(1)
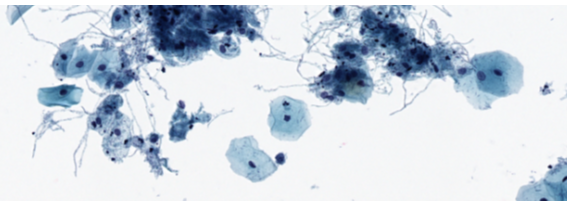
Pap test, light microscopy.
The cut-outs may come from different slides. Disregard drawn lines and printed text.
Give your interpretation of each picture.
This shows fungal organisms morphologically consistent with Candida spp.
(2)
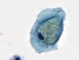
Intermediate squamous cell(s).
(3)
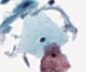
The finding here is superficial squamous cell(s).
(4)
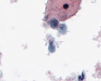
Trichomonas vaginalis.
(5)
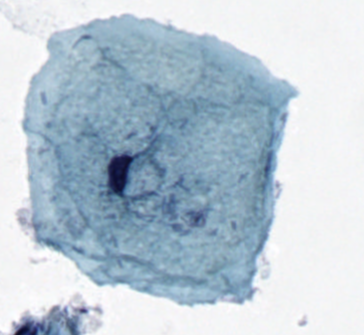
Seen here: intermediate squamous cell(s) (category: normal cellular component).
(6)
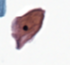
The finding here is superficial squamous cell(s).
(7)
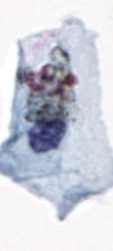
Intermediate squamous cell(s). Category: normal cellular component.
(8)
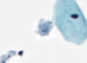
Interpretation: Trichomonas vaginalis.